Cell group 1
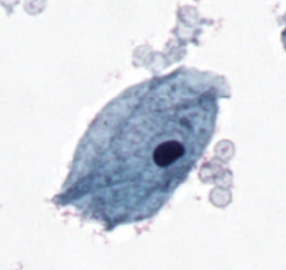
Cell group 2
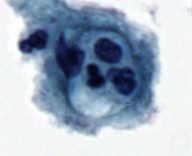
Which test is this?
Gynecologic cytology (Pap test).
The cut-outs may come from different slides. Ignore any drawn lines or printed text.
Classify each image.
Cell group 1: superficial squamous cell(s)
Cell group 2: polymorphonuclear neutrophil(s)